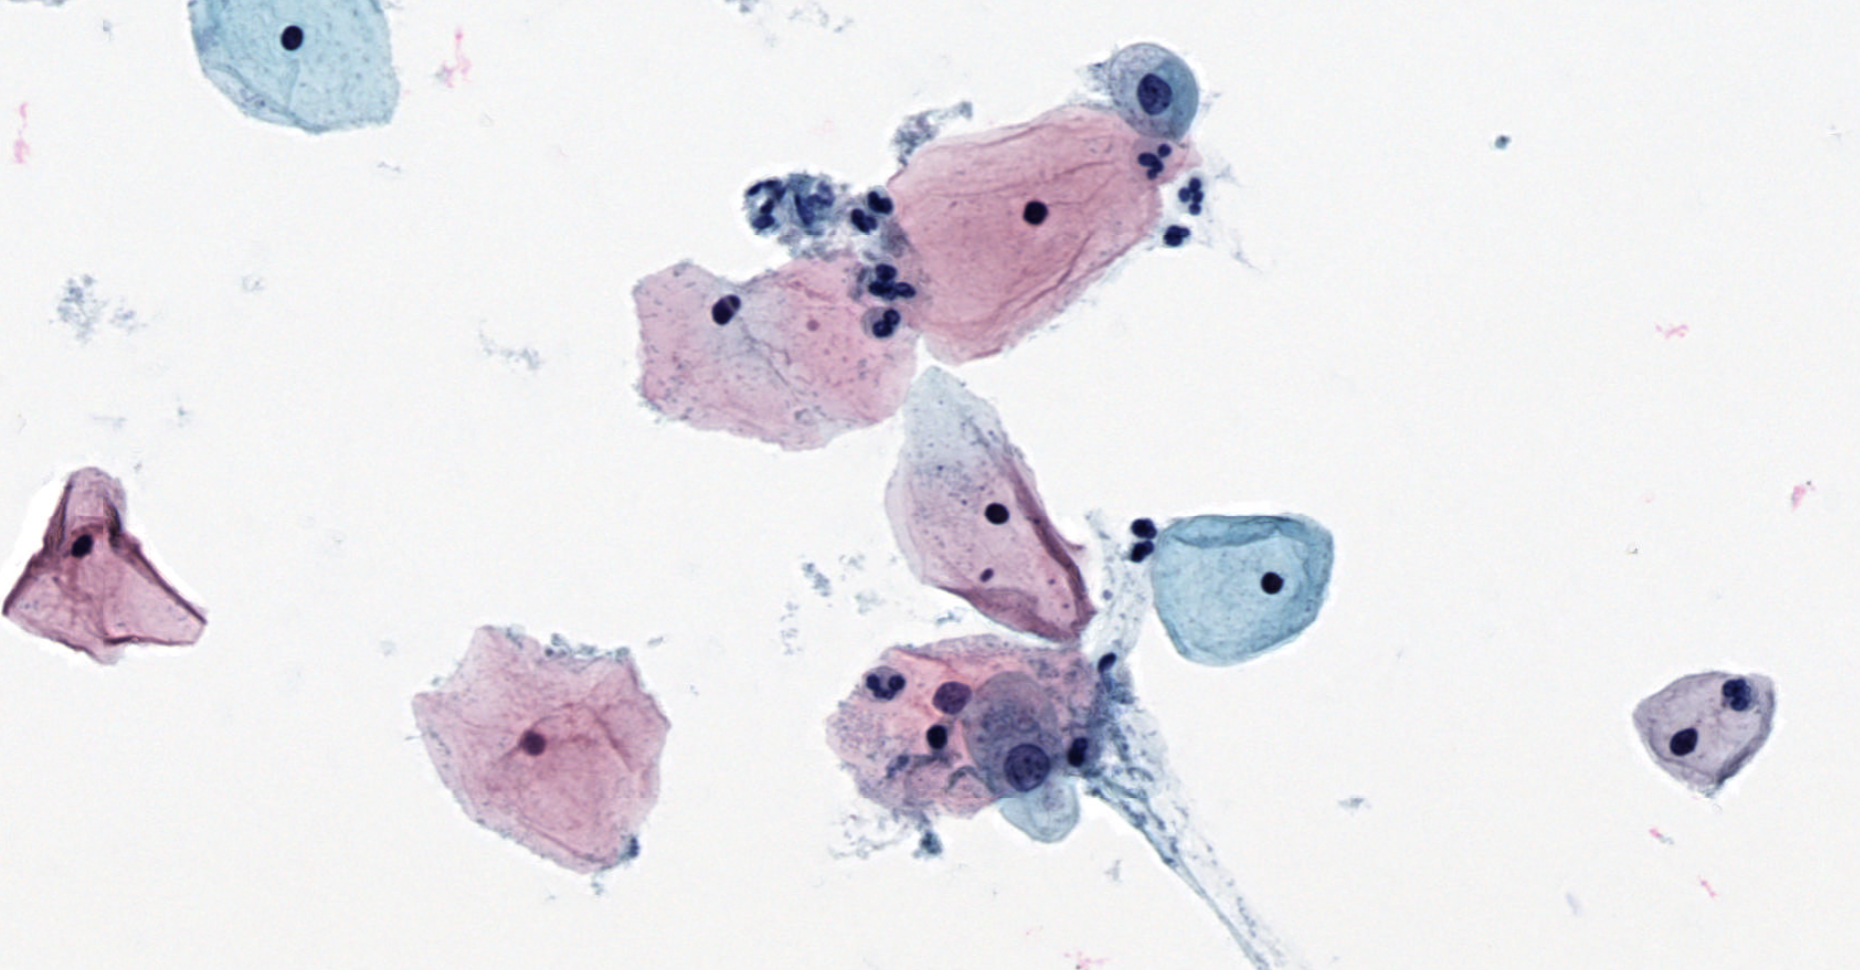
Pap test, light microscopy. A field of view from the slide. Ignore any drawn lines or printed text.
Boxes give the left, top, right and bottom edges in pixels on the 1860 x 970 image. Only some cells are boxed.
1. Intermediate squamous cell(s): left=955, top=628, right=1110, bottom=864